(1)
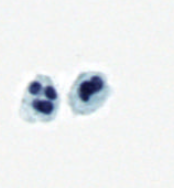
Pap test, light microscopy.
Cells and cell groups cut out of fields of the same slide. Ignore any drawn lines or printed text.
Finding: neutrophil(s)
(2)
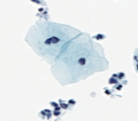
Finding: intermediate squamous cell(s)
Category: normal cellular component
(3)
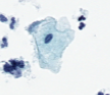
Finding: intermediate squamous cell(s)
Category: normal cellular component
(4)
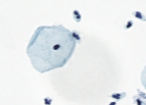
Finding: intermediate squamous cell(s)
Category: normal cellular component
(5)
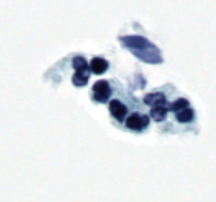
Finding: neutrophil(s)
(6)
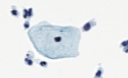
Finding: intermediate squamous cell(s)
Category: normal cellular component